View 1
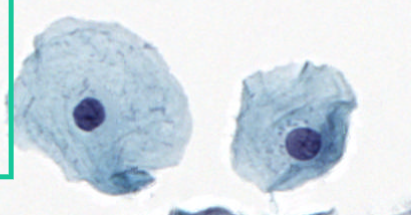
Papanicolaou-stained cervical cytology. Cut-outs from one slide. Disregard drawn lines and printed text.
Finding: intermediate squamous cell(s)
Category: normal cellular component
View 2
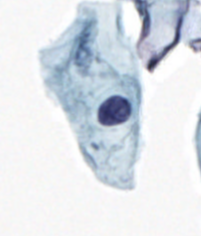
Finding: intermediate squamous cell(s)
Category: normal cellular component
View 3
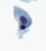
Finding: squamous metaplasia
Category: non-neoplastic finding